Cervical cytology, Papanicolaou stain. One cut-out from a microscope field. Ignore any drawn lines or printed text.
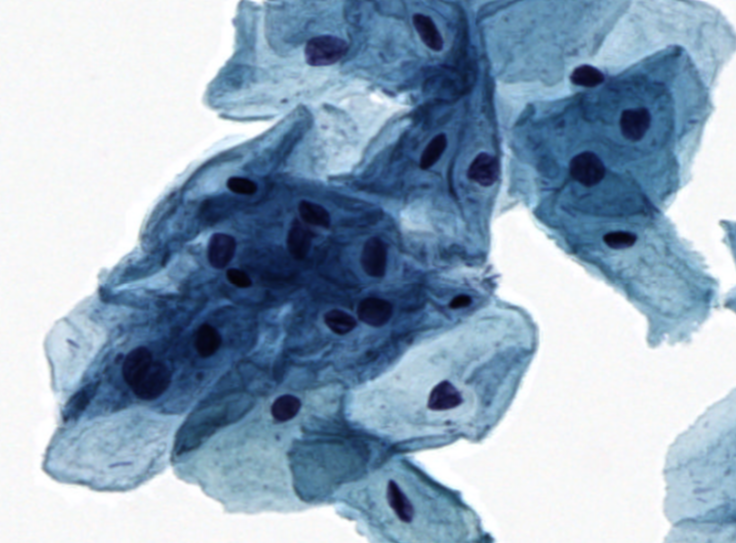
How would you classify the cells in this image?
Seen here: intermediate squamous cell(s) (category: normal cellular component).